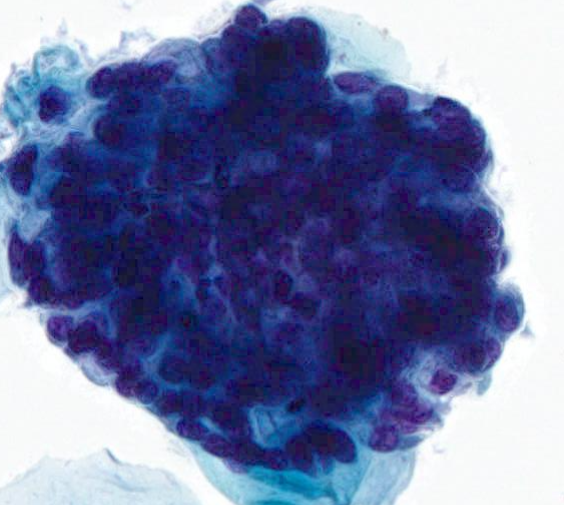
Pap test, light microscopy.
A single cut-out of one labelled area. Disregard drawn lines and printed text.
{"finding": "endometrial cells"}